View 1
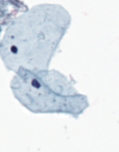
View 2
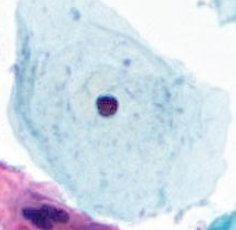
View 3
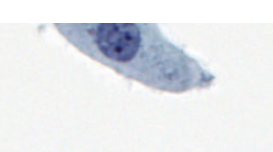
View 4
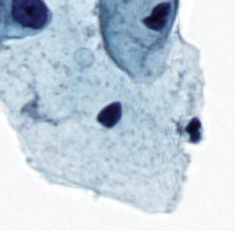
Cervical cytology, Papanicolaou stain.
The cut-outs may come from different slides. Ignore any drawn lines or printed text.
View 1: superficial squamous cell(s)
View 2: superficial squamous cell(s)
View 3: squamous metaplasia
View 4: superficial squamous cell(s)